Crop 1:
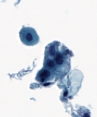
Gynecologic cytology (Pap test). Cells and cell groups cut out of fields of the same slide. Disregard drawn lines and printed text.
Interpretation: parabasal cell(s).
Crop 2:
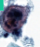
Seen here: HSIL (category: epithelial cell abnormality, squamous).